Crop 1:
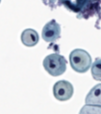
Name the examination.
Gynecologic cytology (Pap test).
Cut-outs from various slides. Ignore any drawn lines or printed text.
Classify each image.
Parabasal cell(s).
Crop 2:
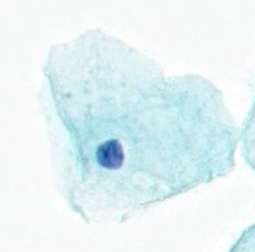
This shows intermediate squamous cell(s).
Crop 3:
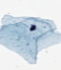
Superficial squamous cell(s).
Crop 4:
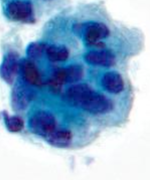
Endocervical glandular cell(s). Category: normal cellular component.
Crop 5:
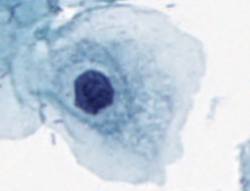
Seen here: intermediate squamous cell(s) (category: normal cellular component).
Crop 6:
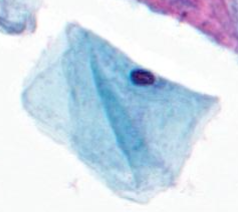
This shows superficial squamous cell(s).
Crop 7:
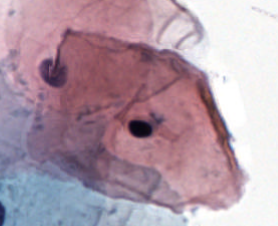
Seen here: superficial squamous cell(s) (category: normal cellular component).
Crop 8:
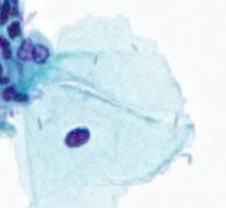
This shows atypical squamous cells of undetermined significance (ASC-US).